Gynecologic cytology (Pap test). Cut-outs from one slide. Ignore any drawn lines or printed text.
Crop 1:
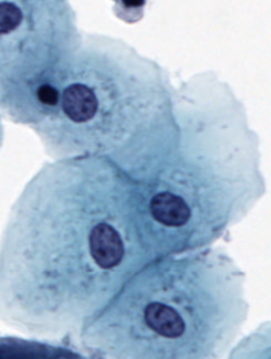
{"finding": "intermediate squamous cell(s)", "category": "normal cellular component"}
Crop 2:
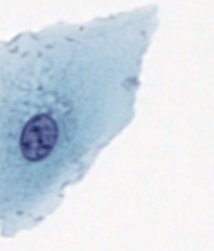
{"finding": "intermediate squamous cell(s)", "category": "normal cellular component"}
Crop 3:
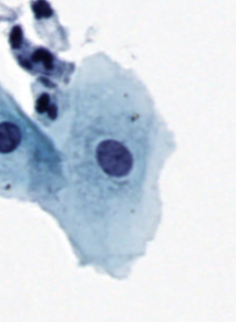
{"finding": "intermediate squamous cell(s)", "category": "normal cellular component"}
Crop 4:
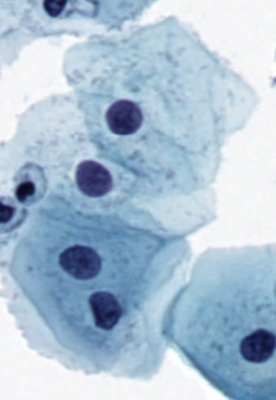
{"finding": "intermediate squamous cell(s)", "category": "normal cellular component"}
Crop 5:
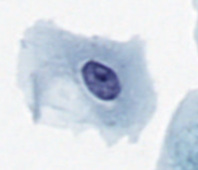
{"finding": "intermediate squamous cell(s)", "category": "normal cellular component"}
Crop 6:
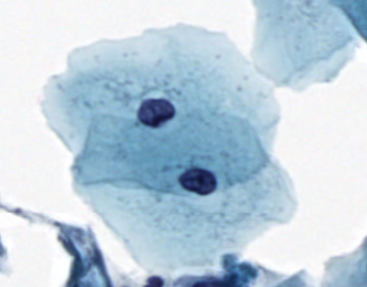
{"finding": "intermediate squamous cell(s)", "category": "normal cellular component"}
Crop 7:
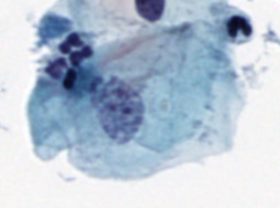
{"finding": "intermediate squamous cell(s)", "category": "normal cellular component"}
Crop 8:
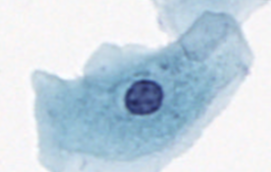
{"finding": "intermediate squamous cell(s)", "category": "normal cellular component"}